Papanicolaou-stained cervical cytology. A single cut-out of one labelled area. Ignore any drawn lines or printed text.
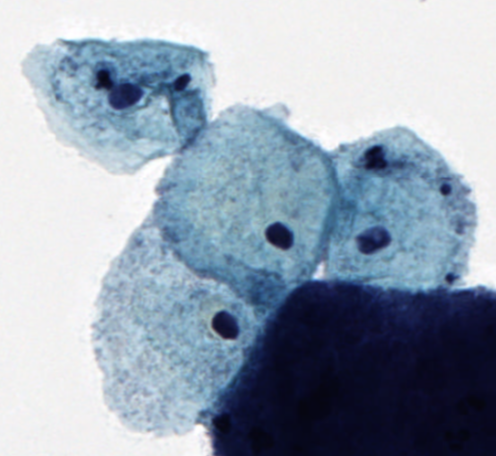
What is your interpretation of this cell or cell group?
Read as intermediate squamous cell(s).